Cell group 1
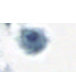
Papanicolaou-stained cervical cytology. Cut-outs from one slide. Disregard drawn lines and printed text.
Finding: Trichomonas vaginalis
Category: organism
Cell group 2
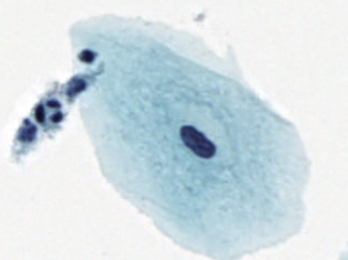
Finding: intermediate squamous cell(s)
Category: normal cellular component
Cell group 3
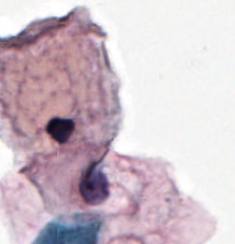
Finding: superficial squamous cell(s)
Category: normal cellular component
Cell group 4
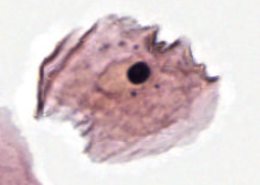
Finding: superficial squamous cell(s)
Category: normal cellular component
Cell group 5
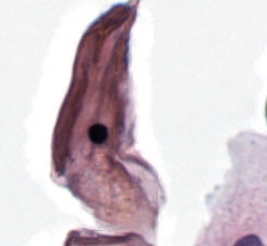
Finding: superficial squamous cell(s)
Category: normal cellular component
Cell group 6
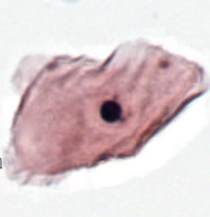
Finding: superficial squamous cell(s)
Category: normal cellular component
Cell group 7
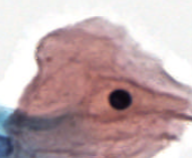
Finding: superficial squamous cell(s)
Category: normal cellular component
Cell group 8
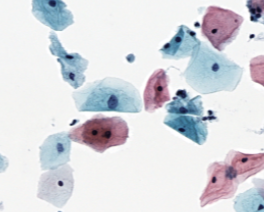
Finding: intermediate squamous cell(s)
Category: normal cellular component